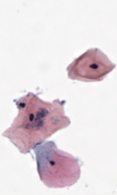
Papanicolaou-stained cervical cytology.
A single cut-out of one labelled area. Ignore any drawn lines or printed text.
The finding here is superficial squamous cell(s).